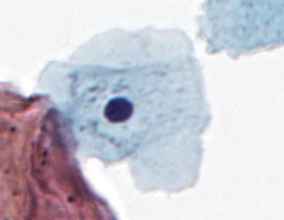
Cervical Pap test under the microscope.
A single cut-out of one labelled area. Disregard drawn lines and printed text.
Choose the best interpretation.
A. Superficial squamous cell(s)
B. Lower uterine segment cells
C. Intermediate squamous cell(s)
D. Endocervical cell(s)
C. Intermediate squamous cell(s)